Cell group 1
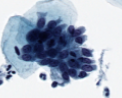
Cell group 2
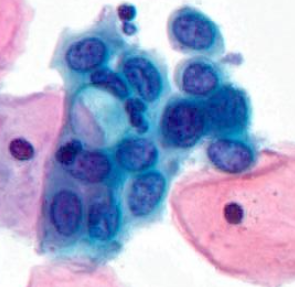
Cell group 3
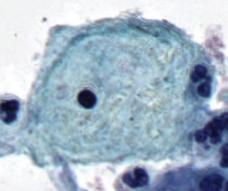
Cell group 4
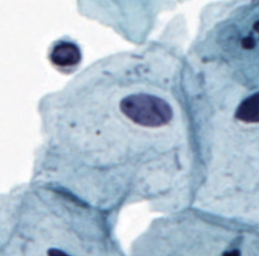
Papanicolaou-stained cervical cytology.
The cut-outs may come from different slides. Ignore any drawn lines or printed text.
Cell group 1: endocervical cell(s)
Cell group 2: squamous metaplasia
Cell group 3: superficial squamous cell(s)
Cell group 4: intermediate squamous cell(s)